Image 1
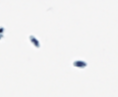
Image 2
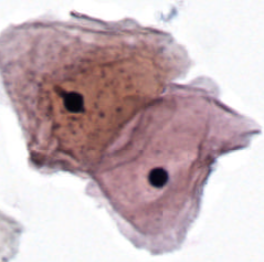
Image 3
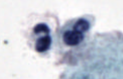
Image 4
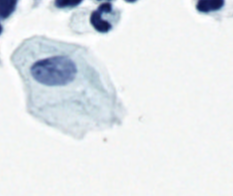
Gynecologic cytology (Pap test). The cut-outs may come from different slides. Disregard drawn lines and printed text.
Image 1: endocervical cell(s)
Image 2: superficial squamous cell(s)
Image 3: polymorphonuclear neutrophil(s)
Image 4: intermediate squamous cell(s)